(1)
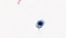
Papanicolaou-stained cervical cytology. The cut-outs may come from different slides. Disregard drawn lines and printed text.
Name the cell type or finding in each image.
Interpretation: neutrophil(s).
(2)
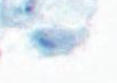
Seen here: Trichomonas vaginalis (category: organism).
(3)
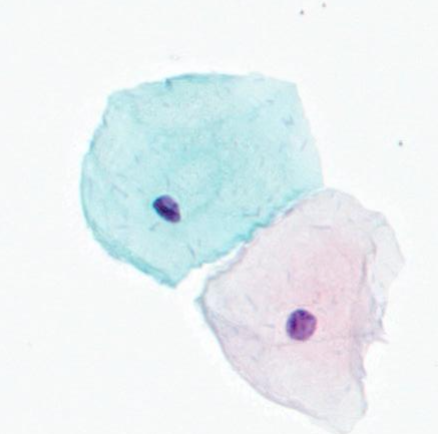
Superficial squamous cell(s).
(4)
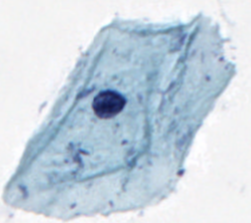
Seen here: intermediate squamous cell(s) (category: normal cellular component).
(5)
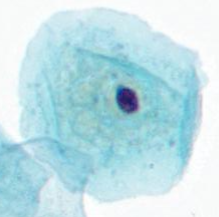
The finding here is superficial squamous cell(s).
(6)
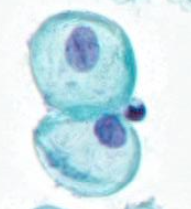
This shows atypical squamous cells of undetermined significance (ASC-US).
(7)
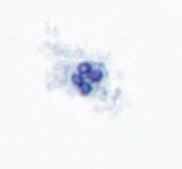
Interpretation: neutrophil(s).
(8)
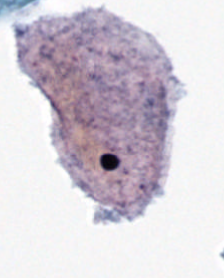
Seen here: Gardnerella vaginalis (category: organism).